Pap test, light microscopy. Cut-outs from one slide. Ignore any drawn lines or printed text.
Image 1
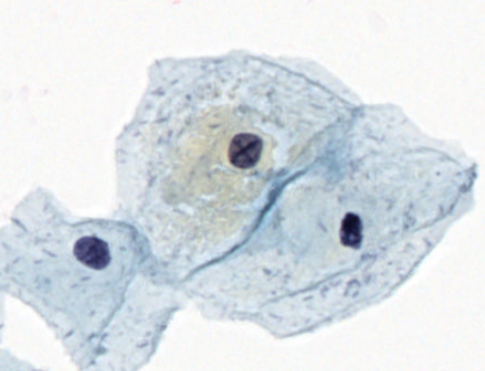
{"finding": "intermediate squamous cell(s)", "category": "normal cellular component"}
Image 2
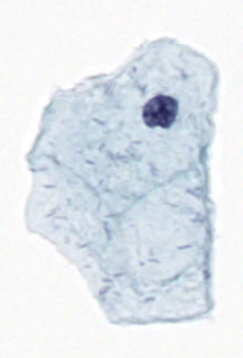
{"finding": "intermediate squamous cell(s)", "category": "normal cellular component"}
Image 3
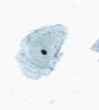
{"finding": "superficial squamous cell(s)", "category": "normal cellular component"}
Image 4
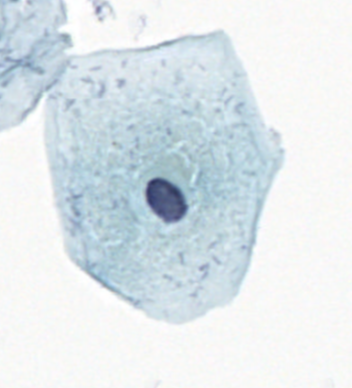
{"finding": "intermediate squamous cell(s)", "category": "normal cellular component"}